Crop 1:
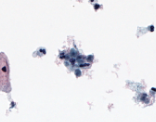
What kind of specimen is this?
Gynecologic cytology (Pap test).
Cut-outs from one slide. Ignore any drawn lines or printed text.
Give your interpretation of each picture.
Seen here: Trichomonas vaginalis (category: organism).
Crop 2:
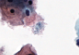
Trichomonas vaginalis.
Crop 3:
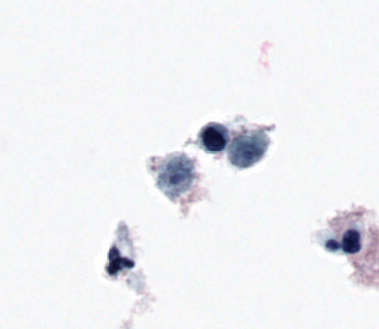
Trichomonas vaginalis. Category: organism.
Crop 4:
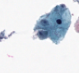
Trichomonas vaginalis.